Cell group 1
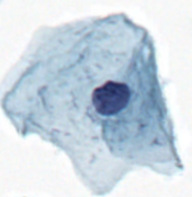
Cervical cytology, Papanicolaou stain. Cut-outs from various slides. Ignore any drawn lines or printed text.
Seen here: intermediate squamous cell(s) (category: normal cellular component).
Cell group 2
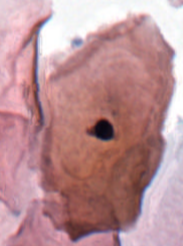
Read as superficial squamous cell(s).
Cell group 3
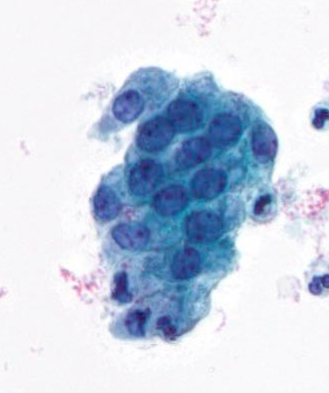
The finding here is endocervical glandular cell(s).
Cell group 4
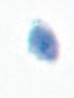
This shows Trichomonas vaginalis.
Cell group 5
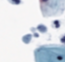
The finding here is Trichomonas vaginalis.
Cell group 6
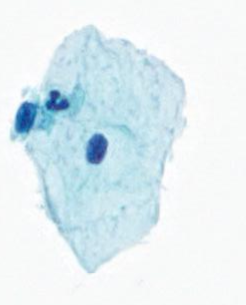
Intermediate squamous cell(s). Category: normal cellular component.